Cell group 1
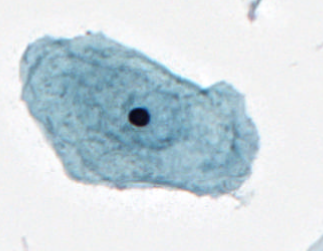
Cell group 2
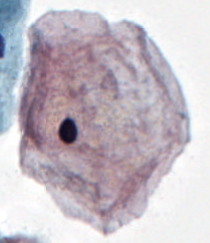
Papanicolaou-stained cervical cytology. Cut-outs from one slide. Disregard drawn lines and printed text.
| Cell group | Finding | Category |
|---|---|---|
| 1 | superficial squamous cell(s) | normal cellular component |
| 2 | superficial squamous cell(s) | normal cellular component |